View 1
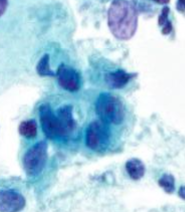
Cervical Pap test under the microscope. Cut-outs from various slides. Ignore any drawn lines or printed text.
Finding: low-grade squamous intraepithelial lesion (LSIL)
Category: epithelial cell abnormality, squamous
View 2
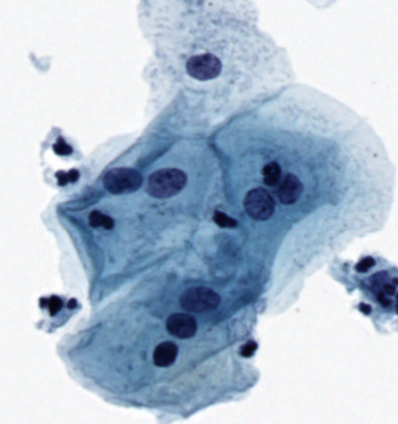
Finding: intermediate squamous cell(s)
Category: normal cellular component
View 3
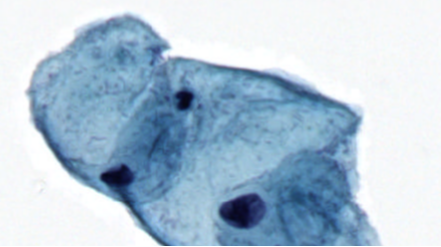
Finding: intermediate squamous cell(s)
Category: normal cellular component
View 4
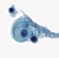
Finding: parabasal cell(s)
Category: normal cellular component